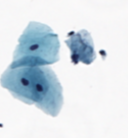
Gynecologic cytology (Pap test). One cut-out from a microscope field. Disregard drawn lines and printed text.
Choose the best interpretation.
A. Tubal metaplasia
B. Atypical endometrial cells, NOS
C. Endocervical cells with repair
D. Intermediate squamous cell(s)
D. Intermediate squamous cell(s)